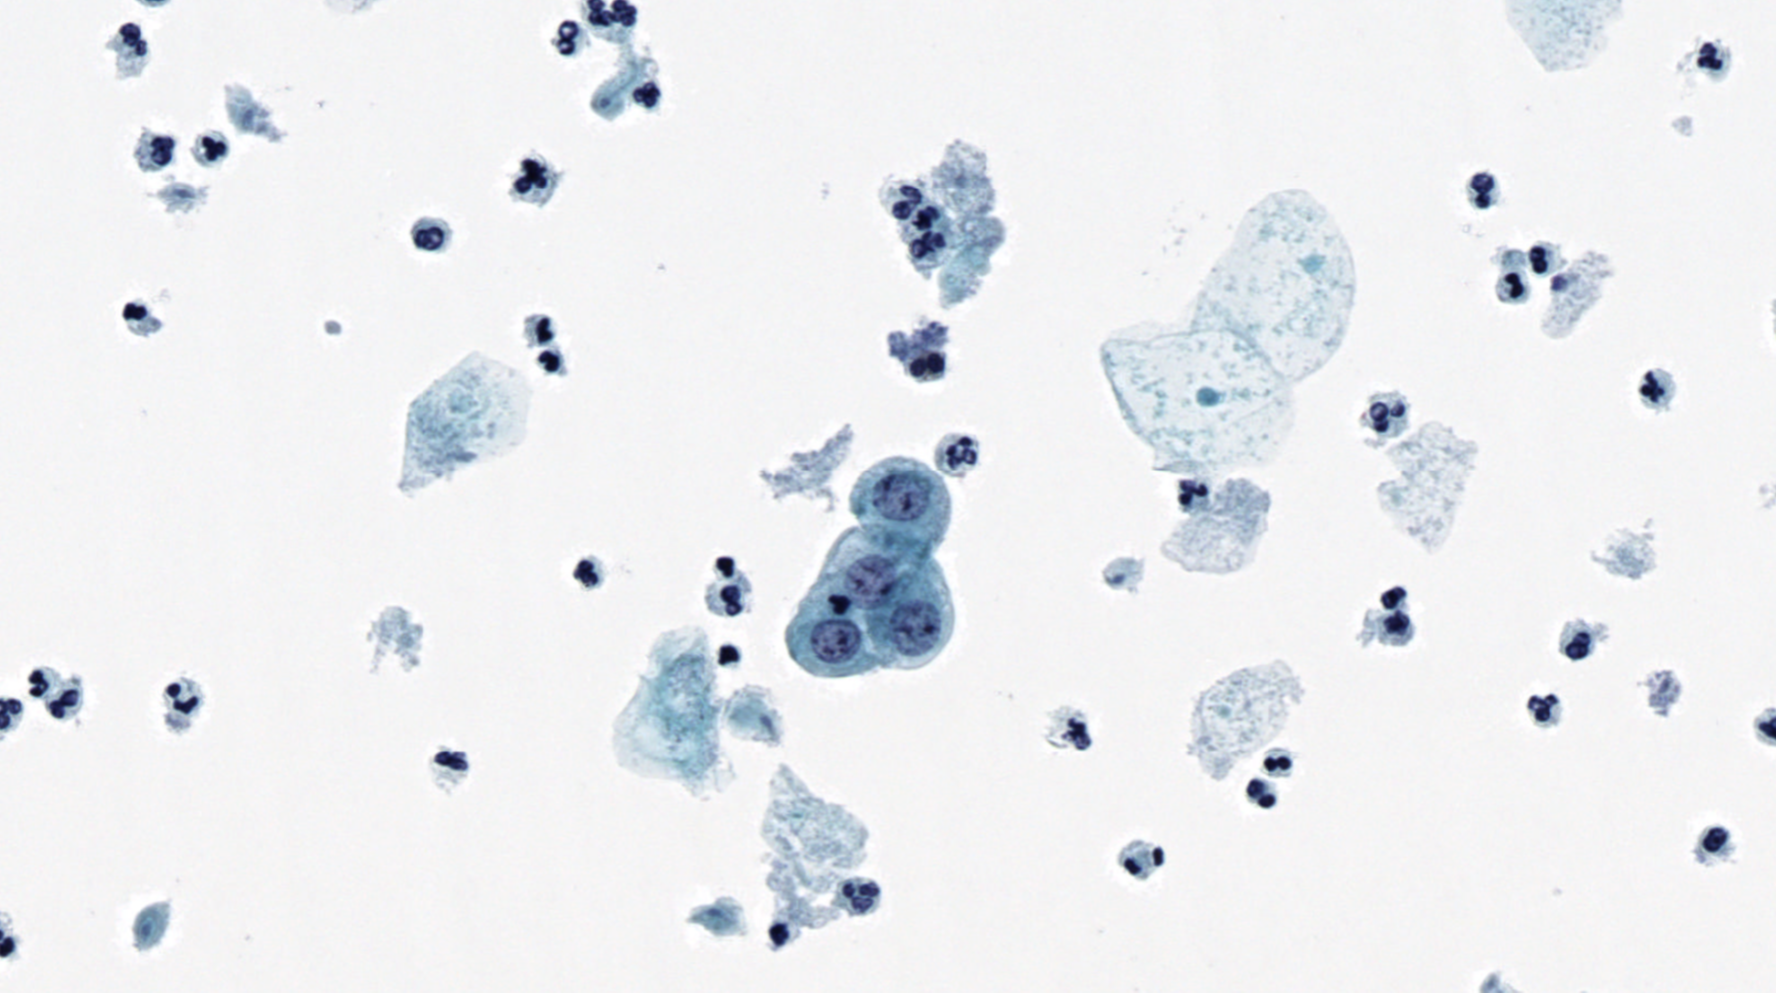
Cervical Pap test under the microscope.
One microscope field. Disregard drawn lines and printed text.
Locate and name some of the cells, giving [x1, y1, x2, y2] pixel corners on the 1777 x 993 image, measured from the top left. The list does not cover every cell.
1. Basal cell(s): [778, 455, 993, 691]
2. Trichomonas vaginalis: [1075, 549, 1180, 623]
3. Superficial squamous cell(s): [1090, 323, 1305, 485]